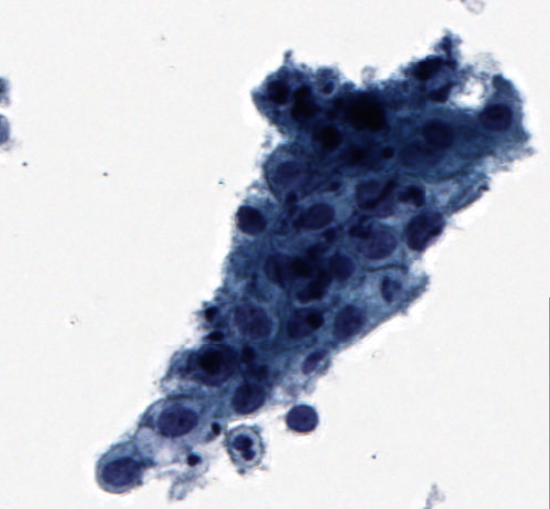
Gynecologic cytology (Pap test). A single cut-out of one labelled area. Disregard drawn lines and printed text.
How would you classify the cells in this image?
Parabasal cell(s).